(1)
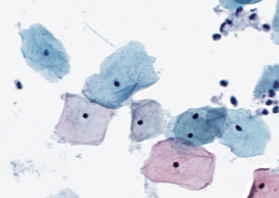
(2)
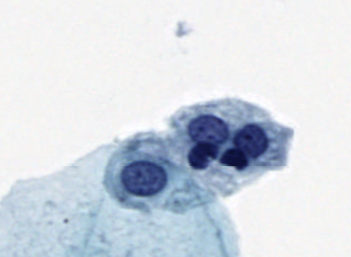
Pap test, light microscopy.
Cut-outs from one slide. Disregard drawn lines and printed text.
Image 1: superficial squamous cell(s)
Image 2: parabasal cell(s)